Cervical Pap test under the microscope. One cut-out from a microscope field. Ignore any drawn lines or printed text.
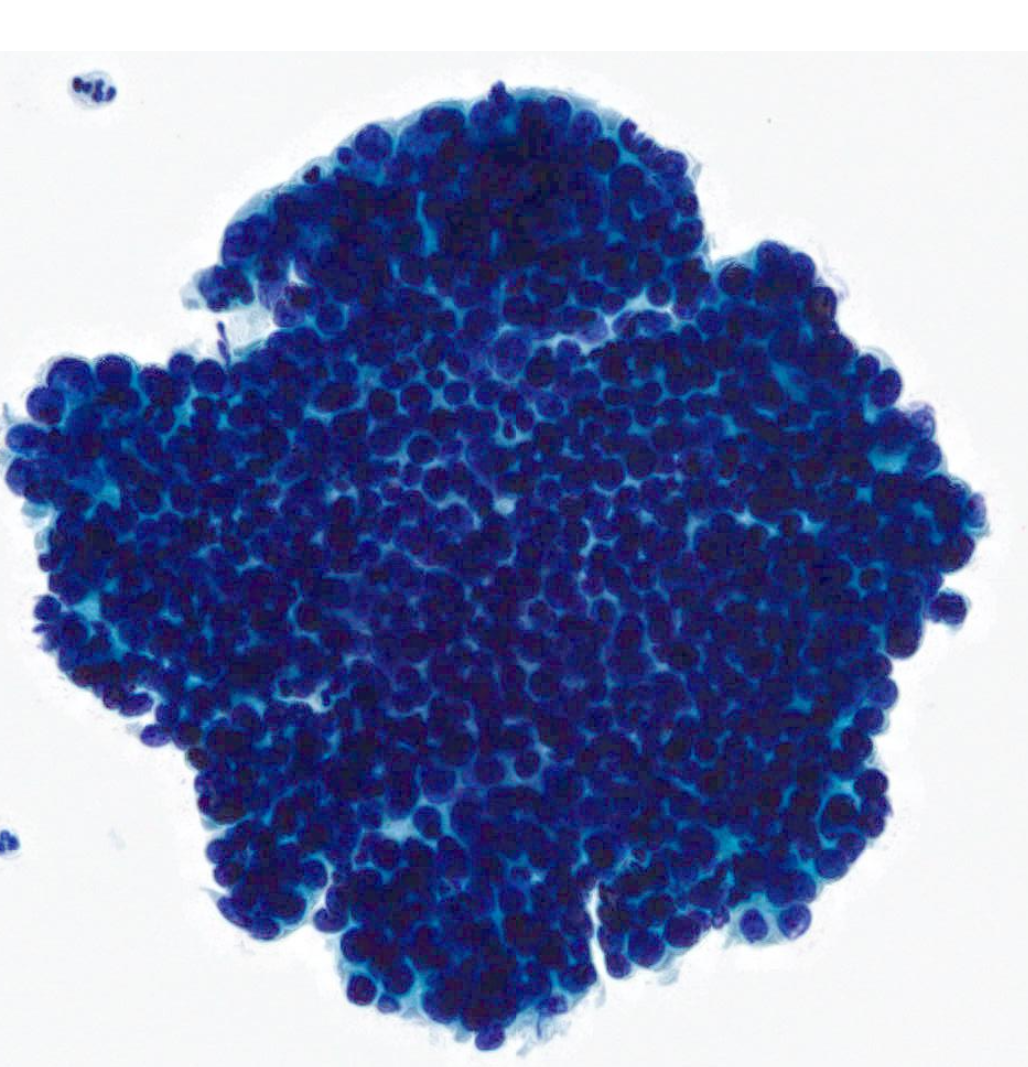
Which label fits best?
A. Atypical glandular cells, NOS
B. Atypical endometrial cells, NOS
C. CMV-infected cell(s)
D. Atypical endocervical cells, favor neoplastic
D. Atypical endocervical cells, favor neoplastic